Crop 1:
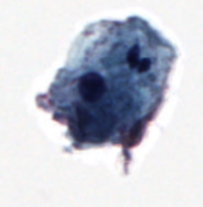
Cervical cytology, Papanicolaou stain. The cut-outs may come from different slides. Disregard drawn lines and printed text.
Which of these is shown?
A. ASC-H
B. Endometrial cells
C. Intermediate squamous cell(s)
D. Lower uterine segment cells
C. Intermediate squamous cell(s)
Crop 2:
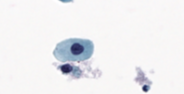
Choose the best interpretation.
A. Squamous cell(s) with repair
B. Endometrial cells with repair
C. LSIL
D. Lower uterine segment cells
C. LSIL
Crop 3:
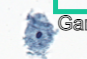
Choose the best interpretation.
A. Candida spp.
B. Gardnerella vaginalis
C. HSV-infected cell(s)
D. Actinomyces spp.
B. Gardnerella vaginalis